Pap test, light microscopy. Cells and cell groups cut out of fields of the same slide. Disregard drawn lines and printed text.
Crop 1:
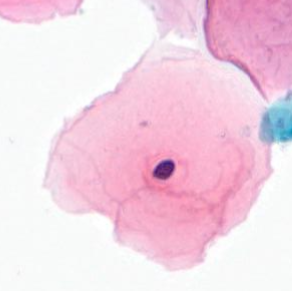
Finding: superficial squamous cell(s)
Category: normal cellular component
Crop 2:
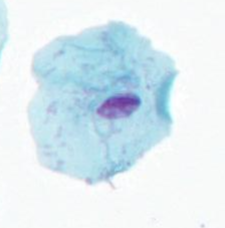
Finding: intermediate squamous cell(s)
Category: normal cellular component
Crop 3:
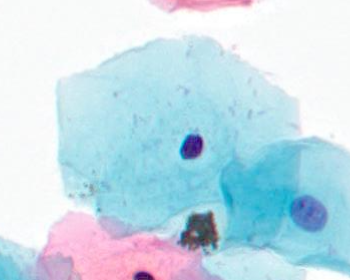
Finding: superficial squamous cell(s)
Category: normal cellular component
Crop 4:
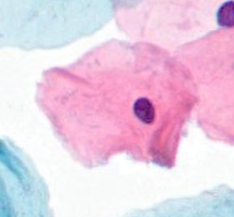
Finding: superficial squamous cell(s)
Category: normal cellular component